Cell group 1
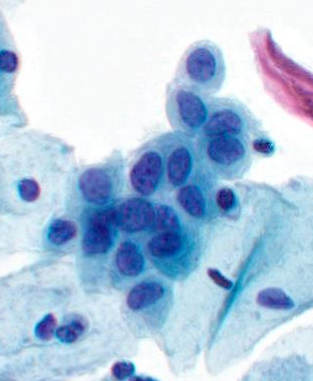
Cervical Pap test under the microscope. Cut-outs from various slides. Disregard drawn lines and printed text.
{"finding": "squamous metaplasia", "category": "non-neoplastic finding"}
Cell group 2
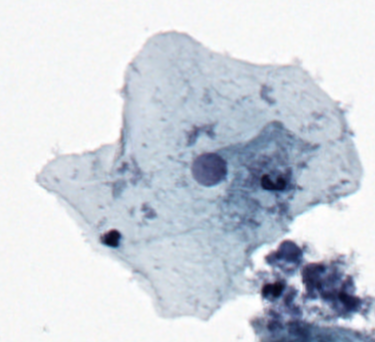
{"finding": "superficial squamous cell(s)", "category": "normal cellular component"}
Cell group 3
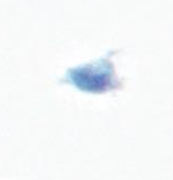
{"finding": "Trichomonas vaginalis", "category": "organism"}
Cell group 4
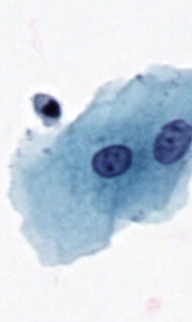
{"finding": "intermediate squamous cell(s)", "category": "normal cellular component"}
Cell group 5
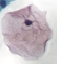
{"finding": "superficial squamous cell(s)", "category": "normal cellular component"}